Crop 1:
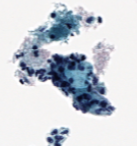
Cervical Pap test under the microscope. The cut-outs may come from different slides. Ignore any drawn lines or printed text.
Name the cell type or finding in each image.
Neutrophil(s).
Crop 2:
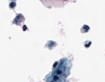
Trichomonas vaginalis. Category: organism.
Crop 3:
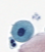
Seen here: squamous metaplasia (category: non-neoplastic finding).
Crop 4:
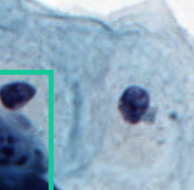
Intermediate squamous cell(s).
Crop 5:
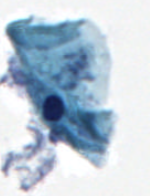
Superficial squamous cell(s). Category: normal cellular component.